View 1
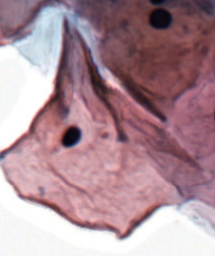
Gynecologic cytology (Pap test).
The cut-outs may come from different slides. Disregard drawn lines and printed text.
The finding here is superficial squamous cell(s).
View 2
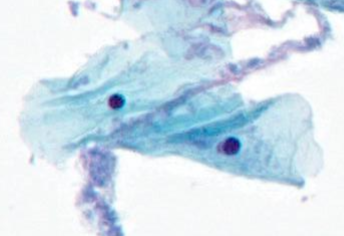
The finding here is superficial squamous cell(s).
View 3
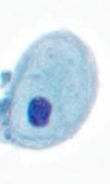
This shows intermediate squamous cell(s).
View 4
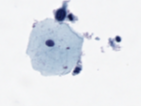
Interpretation: intermediate squamous cell(s).
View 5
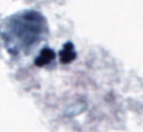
Read as polymorphonuclear neutrophil(s).